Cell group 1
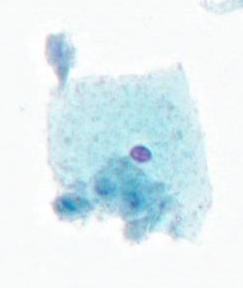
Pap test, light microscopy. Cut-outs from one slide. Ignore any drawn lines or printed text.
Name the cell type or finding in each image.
Trichomonas vaginalis.
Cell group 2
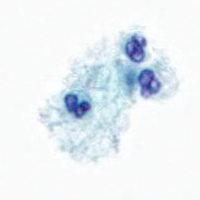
This shows neutrophil(s).
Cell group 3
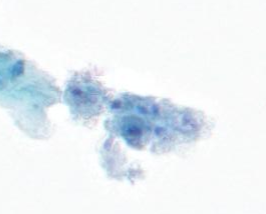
Seen here: Trichomonas vaginalis (category: organism).
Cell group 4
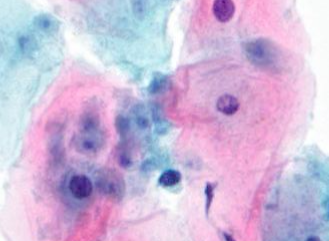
Read as Trichomonas vaginalis.
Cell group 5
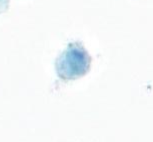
The finding here is Trichomonas vaginalis.
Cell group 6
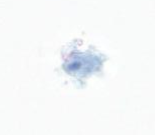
The finding here is Trichomonas vaginalis.